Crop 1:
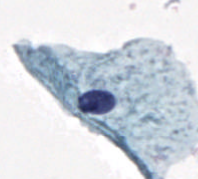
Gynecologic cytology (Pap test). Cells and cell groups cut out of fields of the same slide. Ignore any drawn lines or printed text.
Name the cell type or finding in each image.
Read as intermediate squamous cell(s).
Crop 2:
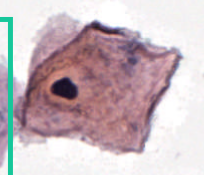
Interpretation: ASC-US.
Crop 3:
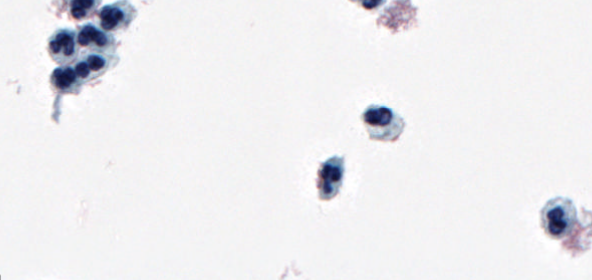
Interpretation: polymorphonuclear neutrophil(s).
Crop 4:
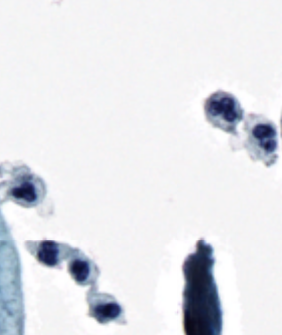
Read as polymorphonuclear neutrophil(s).
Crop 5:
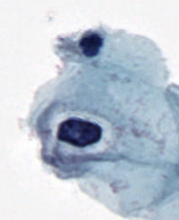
Seen here: low-grade squamous intraepithelial lesion (LSIL) (category: epithelial cell abnormality, squamous).
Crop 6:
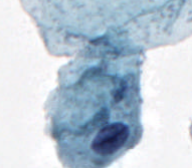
Seen here: intermediate squamous cell(s) (category: normal cellular component).